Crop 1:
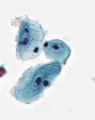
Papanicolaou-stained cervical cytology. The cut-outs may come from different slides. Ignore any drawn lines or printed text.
{"finding": "superficial squamous cell(s)", "category": "normal cellular component"}
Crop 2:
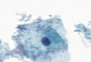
{"finding": "Gardnerella vaginalis", "category": "organism"}
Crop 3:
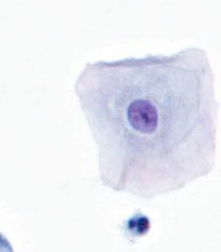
{"finding": "intermediate squamous cell(s)", "category": "normal cellular component"}